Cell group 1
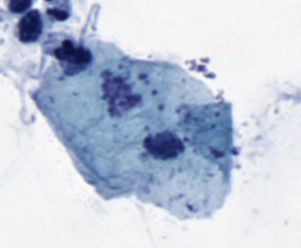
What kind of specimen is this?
Papanicolaou-stained cervical cytology.
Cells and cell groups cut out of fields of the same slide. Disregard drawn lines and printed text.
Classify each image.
Interpretation: intermediate squamous cell(s).
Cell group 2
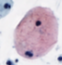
Read as superficial squamous cell(s).
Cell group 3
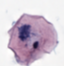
Superficial squamous cell(s). Category: normal cellular component.
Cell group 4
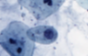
Read as parabasal cell(s).
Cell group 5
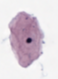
The finding here is superficial squamous cell(s).
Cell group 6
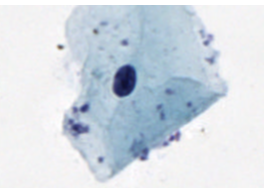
Superficial squamous cell(s). Category: normal cellular component.
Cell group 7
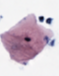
The finding here is superficial squamous cell(s).
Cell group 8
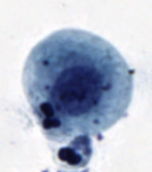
This shows atypical squamous cells of undetermined significance (ASC-US).